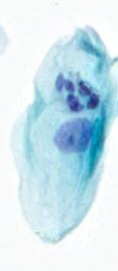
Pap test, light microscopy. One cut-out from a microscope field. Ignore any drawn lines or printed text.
Interpretation: intermediate squamous cell(s).